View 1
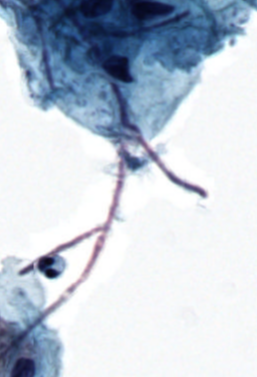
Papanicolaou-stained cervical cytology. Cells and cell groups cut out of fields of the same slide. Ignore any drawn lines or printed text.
Fungal organisms morphologically consistent with Candida spp. Category: organism.
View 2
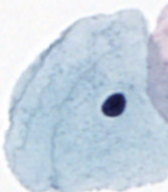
Intermediate squamous cell(s).
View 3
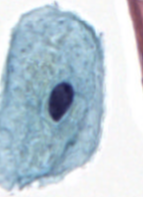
Seen here: intermediate squamous cell(s) (category: normal cellular component).
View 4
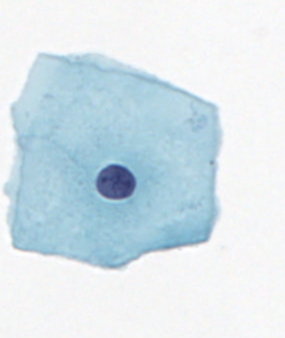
Intermediate squamous cell(s). Category: normal cellular component.